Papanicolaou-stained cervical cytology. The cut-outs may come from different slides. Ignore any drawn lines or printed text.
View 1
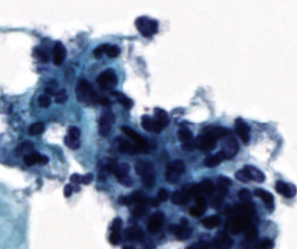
Read as neutrophil(s).
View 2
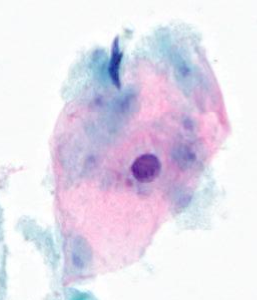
Trichomonas vaginalis. Category: organism.